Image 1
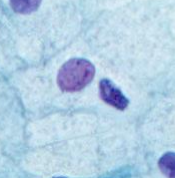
Pap test, light microscopy.
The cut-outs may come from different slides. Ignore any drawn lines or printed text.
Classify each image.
Seen here: intermediate squamous cell(s) (category: normal cellular component).
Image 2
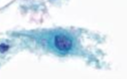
Squamous metaplasia.
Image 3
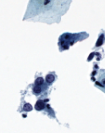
HSIL.